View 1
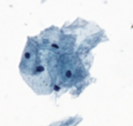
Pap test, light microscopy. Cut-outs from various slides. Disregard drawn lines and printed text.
{"finding": "Gardnerella vaginalis", "category": "organism"}
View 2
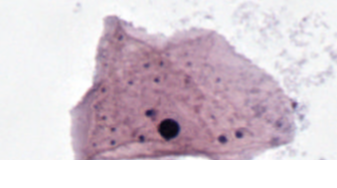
{"finding": "superficial squamous cell(s)", "category": "normal cellular component"}
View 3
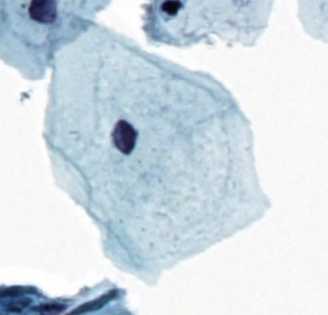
{"finding": "superficial squamous cell(s)", "category": "normal cellular component"}
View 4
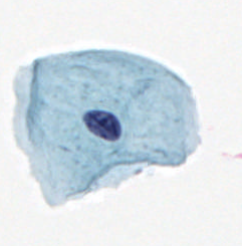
{"finding": "intermediate squamous cell(s)", "category": "normal cellular component"}